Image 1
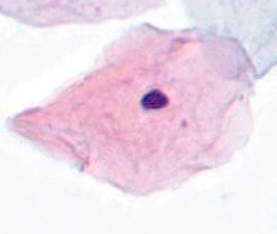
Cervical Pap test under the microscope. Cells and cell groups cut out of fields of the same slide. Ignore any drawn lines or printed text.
Finding: superficial squamous cell(s)
Category: normal cellular component
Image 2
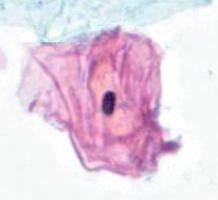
Finding: superficial squamous cell(s)
Category: normal cellular component
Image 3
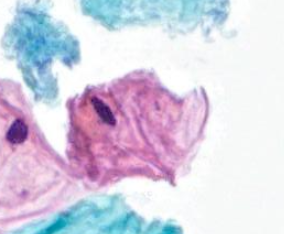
Finding: atypical squamous cells of undetermined significance (ASC-US)
Category: epithelial cell abnormality, squamous
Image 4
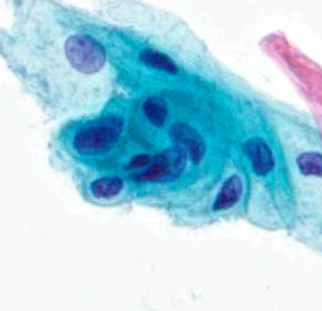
Finding: low-grade squamous intraepithelial lesion (LSIL)
Category: epithelial cell abnormality, squamous